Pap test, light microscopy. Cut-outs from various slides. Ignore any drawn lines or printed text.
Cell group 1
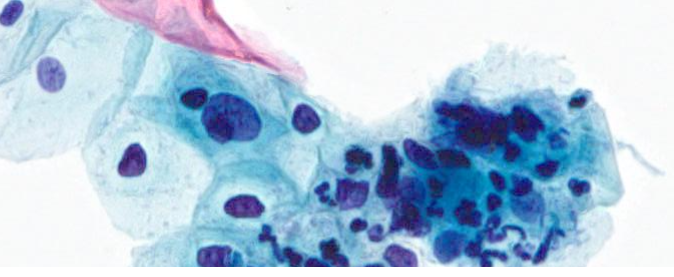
Interpretation: ASC-US.
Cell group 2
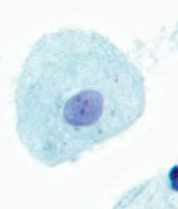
Interpretation: intermediate squamous cell(s).
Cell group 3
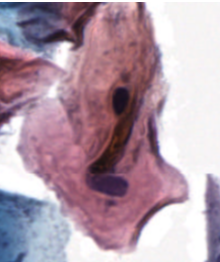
Superficial squamous cell(s). Category: normal cellular component.
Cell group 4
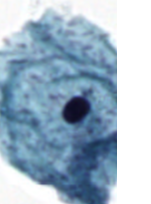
Superficial squamous cell(s). Category: normal cellular component.